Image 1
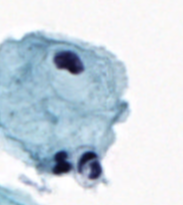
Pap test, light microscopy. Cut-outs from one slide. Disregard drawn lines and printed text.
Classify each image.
Superficial squamous cell(s). Category: normal cellular component.
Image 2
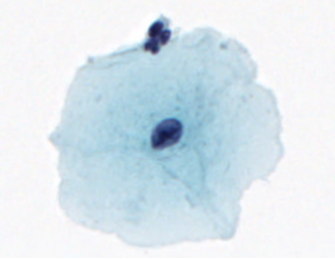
Intermediate squamous cell(s).
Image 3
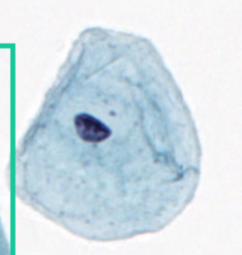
The finding here is intermediate squamous cell(s).
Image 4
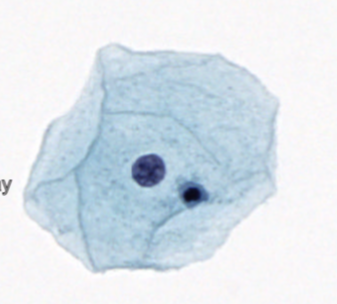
Intermediate squamous cell(s). Category: normal cellular component.
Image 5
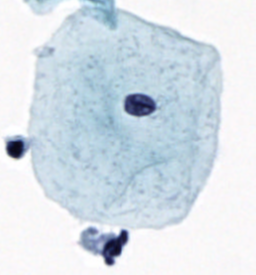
Seen here: intermediate squamous cell(s) (category: normal cellular component).